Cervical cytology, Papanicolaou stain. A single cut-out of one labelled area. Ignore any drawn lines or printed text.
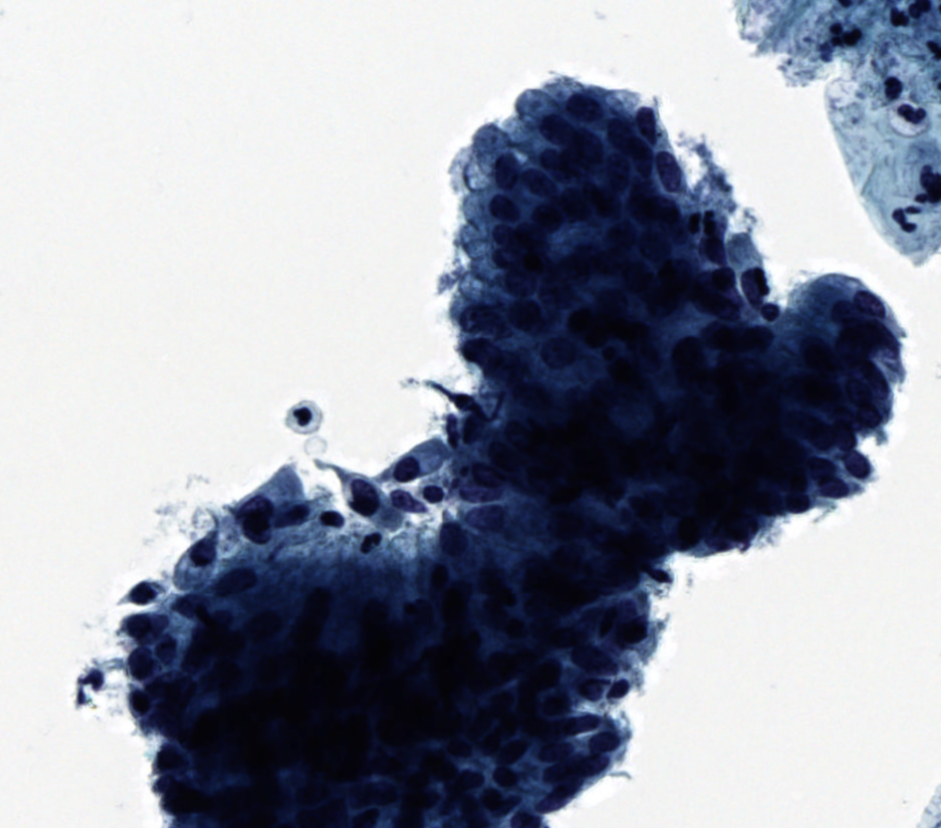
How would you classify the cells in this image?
Endocervical glandular cell(s).